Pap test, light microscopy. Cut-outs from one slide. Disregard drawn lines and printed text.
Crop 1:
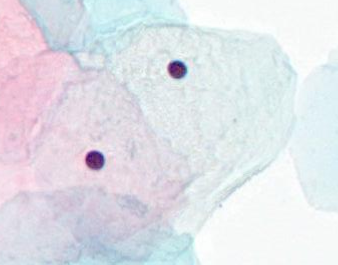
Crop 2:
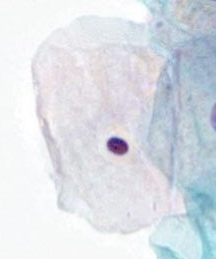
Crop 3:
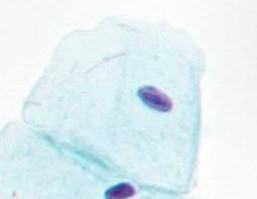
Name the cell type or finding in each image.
Crop 1: superficial squamous cell(s)
Crop 2: superficial squamous cell(s)
Crop 3: intermediate squamous cell(s)